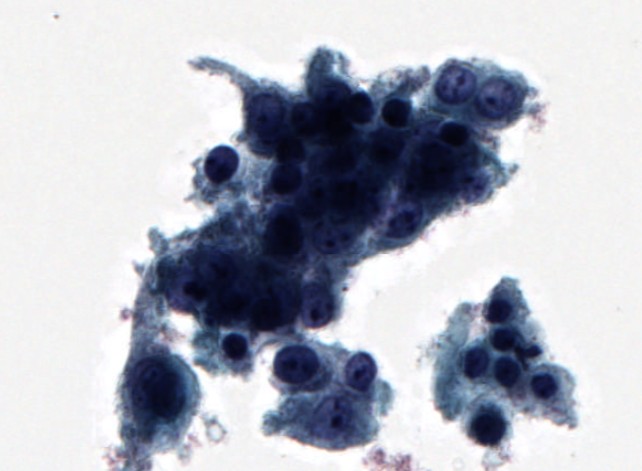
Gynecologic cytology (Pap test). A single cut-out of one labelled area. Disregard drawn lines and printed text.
Seen here: adenocarcinoma, not otherwise specified (category: epithelial cell abnormality, glandular).